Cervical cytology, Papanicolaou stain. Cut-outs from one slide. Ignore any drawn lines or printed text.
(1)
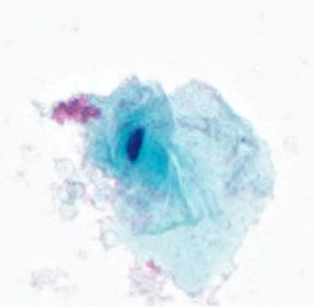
Superficial squamous cell(s). Category: normal cellular component.
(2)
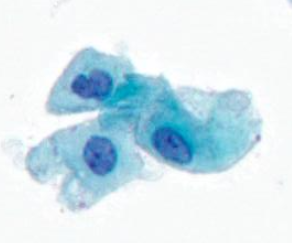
Squamous metaplasia.
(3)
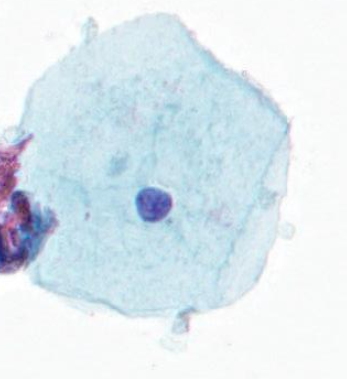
This shows intermediate squamous cell(s).
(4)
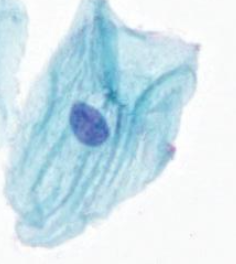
Interpretation: intermediate squamous cell(s).
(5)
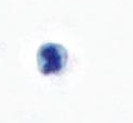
This shows neutrophil(s).
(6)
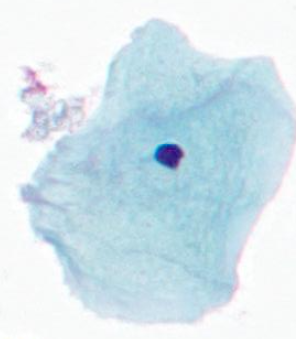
Interpretation: superficial squamous cell(s).